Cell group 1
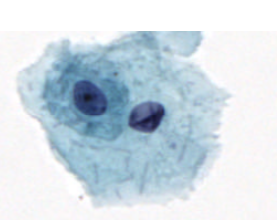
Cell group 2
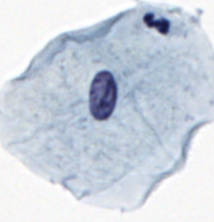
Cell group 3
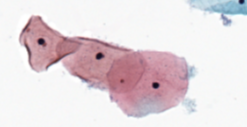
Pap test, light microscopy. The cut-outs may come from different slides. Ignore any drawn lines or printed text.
Cell group 1: intermediate squamous cell(s)
Cell group 2: intermediate squamous cell(s)
Cell group 3: superficial squamous cell(s)